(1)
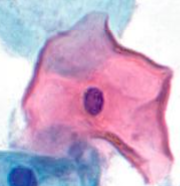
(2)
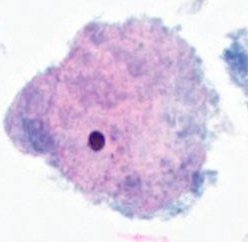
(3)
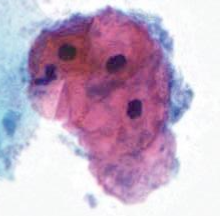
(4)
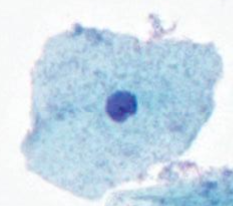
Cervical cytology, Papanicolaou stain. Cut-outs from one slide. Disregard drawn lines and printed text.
Image 1: superficial squamous cell(s)
Image 2: Gardnerella vaginalis
Image 3: Gardnerella vaginalis
Image 4: intermediate squamous cell(s)